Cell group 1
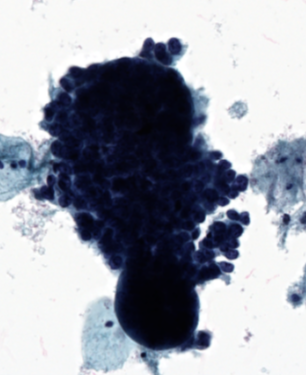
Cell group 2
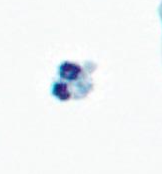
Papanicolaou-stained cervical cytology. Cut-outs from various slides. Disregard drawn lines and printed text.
Cell group 1: endometrial cells
Cell group 2: polymorphonuclear neutrophil(s)